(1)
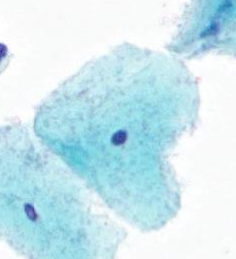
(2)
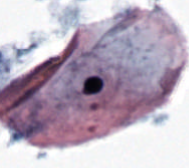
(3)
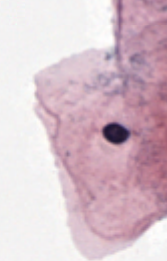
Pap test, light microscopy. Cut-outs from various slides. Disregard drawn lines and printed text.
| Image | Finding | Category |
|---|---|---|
| 1 | superficial squamous cell(s) | normal cellular component |
| 2 | superficial squamous cell(s) | normal cellular component |
| 3 | superficial squamous cell(s) | normal cellular component |